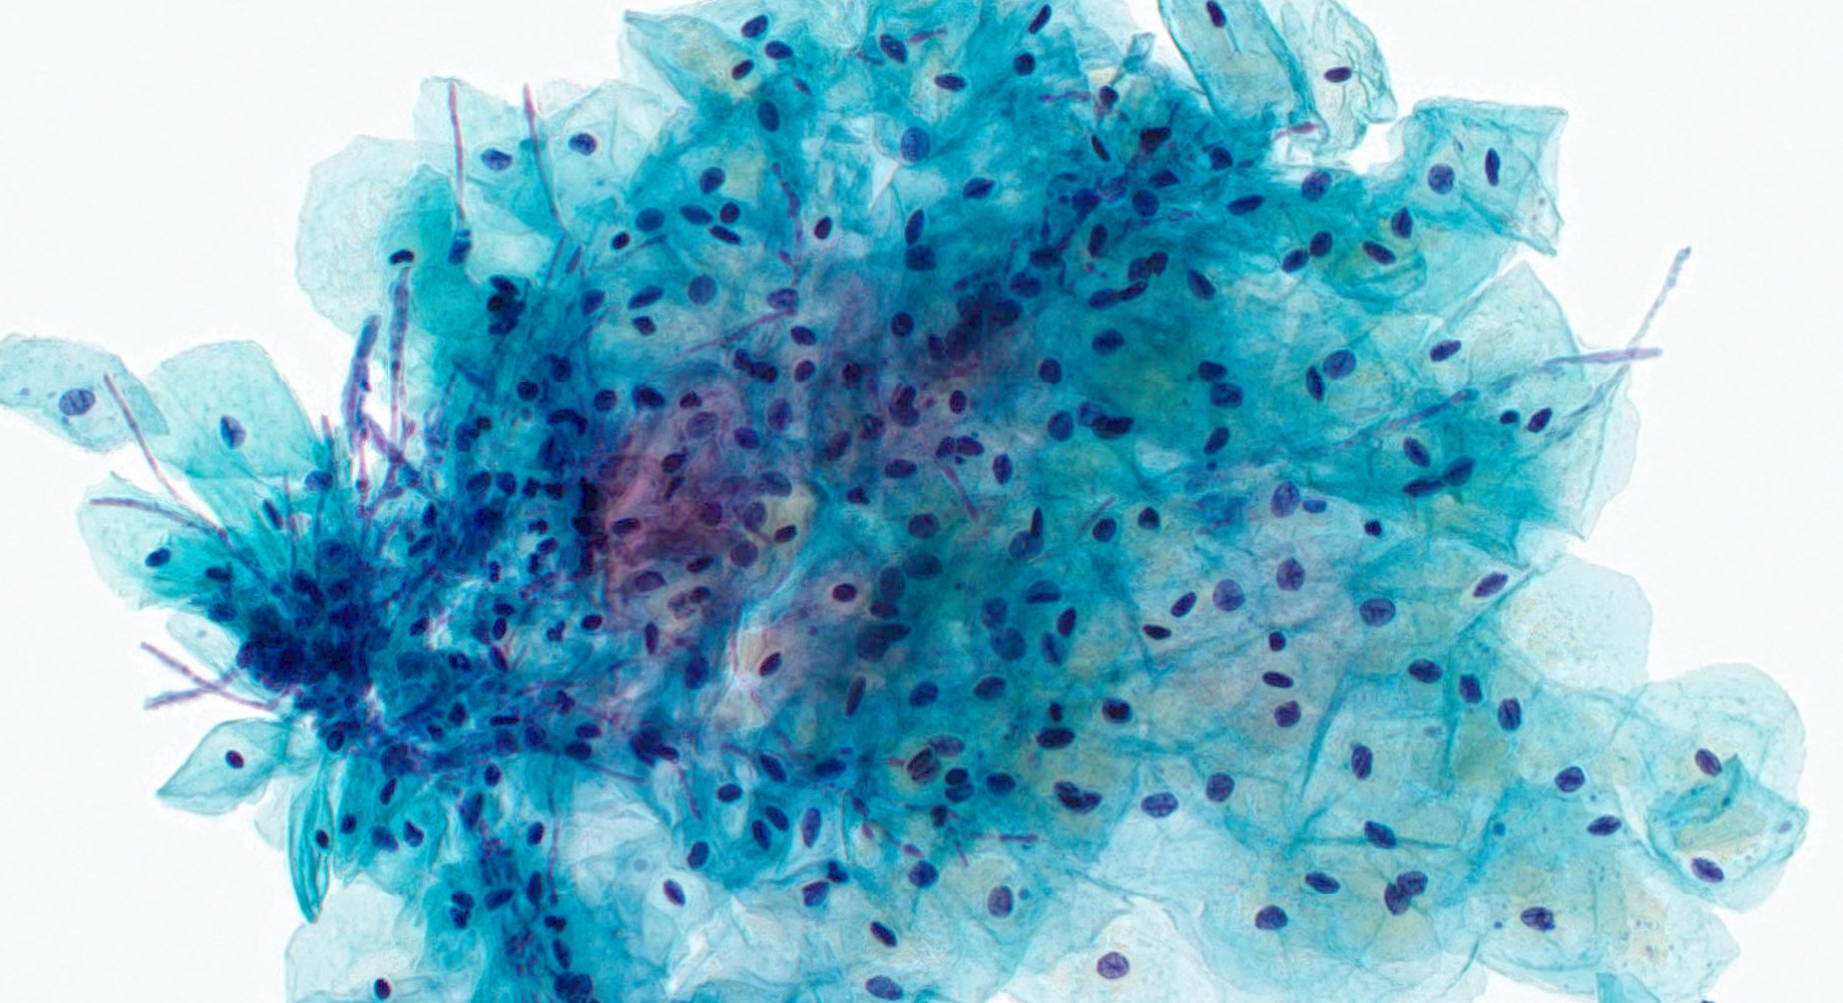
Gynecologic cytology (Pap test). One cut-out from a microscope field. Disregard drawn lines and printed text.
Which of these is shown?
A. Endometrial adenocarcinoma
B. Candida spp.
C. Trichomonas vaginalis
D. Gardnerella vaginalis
B. Candida spp.